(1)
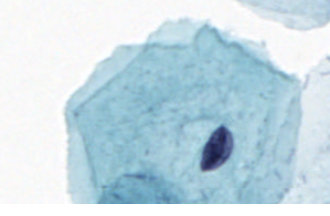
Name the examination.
Gynecologic cytology (Pap test).
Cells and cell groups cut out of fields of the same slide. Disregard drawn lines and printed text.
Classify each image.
This shows intermediate squamous cell(s).
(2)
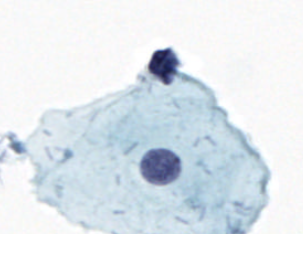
The finding here is intermediate squamous cell(s).
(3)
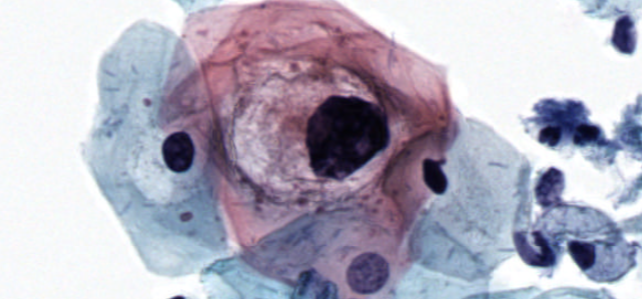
This shows LSIL.
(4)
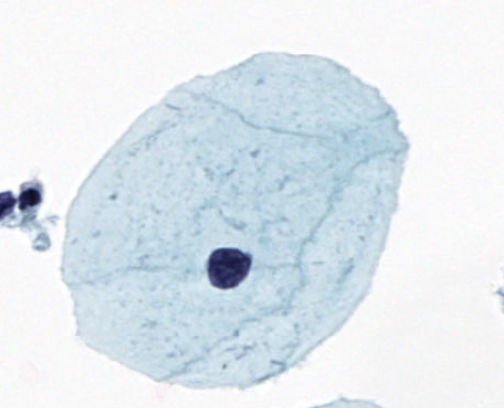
Intermediate squamous cell(s).
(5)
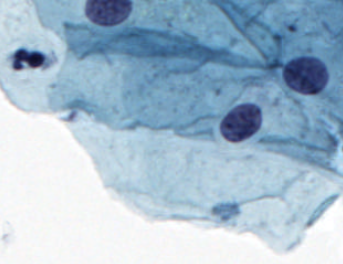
This shows intermediate squamous cell(s).
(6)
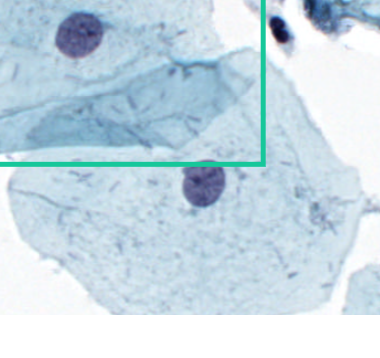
Seen here: intermediate squamous cell(s) (category: normal cellular component).